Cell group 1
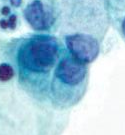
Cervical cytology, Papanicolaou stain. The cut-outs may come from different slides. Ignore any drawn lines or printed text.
Finding: endocervical glandular cell(s)
Category: normal cellular component
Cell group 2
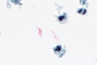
Finding: polymorphonuclear neutrophil(s)
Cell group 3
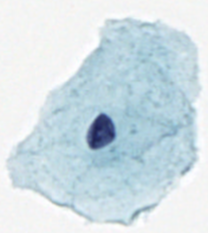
Finding: intermediate squamous cell(s)
Category: normal cellular component
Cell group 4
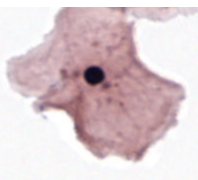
Finding: superficial squamous cell(s)
Category: normal cellular component